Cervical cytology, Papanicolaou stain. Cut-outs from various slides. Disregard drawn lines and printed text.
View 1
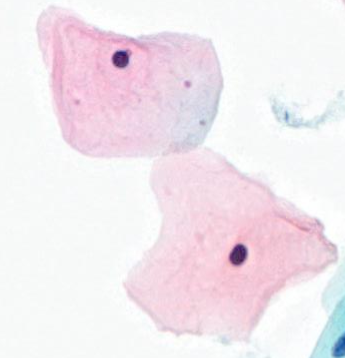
Superficial squamous cell(s).
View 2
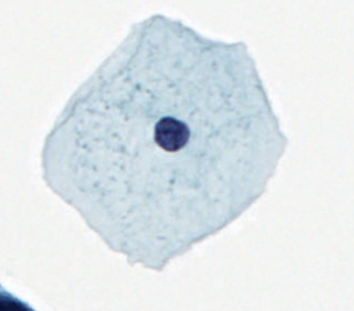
This shows intermediate squamous cell(s).
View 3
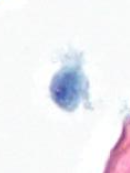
The finding here is Trichomonas vaginalis.